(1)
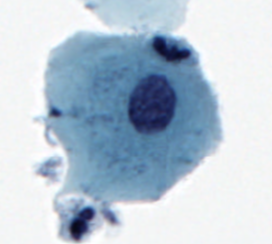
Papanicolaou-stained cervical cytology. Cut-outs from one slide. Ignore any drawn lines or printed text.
Finding: atypical squamous cells of undetermined significance (ASC-US)
Category: epithelial cell abnormality, squamous
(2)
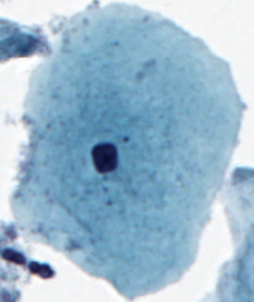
Finding: superficial squamous cell(s)
Category: normal cellular component